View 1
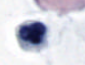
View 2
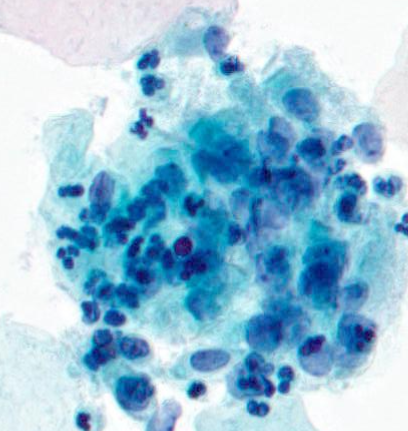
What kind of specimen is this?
Pap test, light microscopy.
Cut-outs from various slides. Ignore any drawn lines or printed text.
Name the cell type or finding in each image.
View 1: polymorphonuclear neutrophil(s)
View 2: endocervical cell(s)